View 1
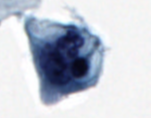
Gynecologic cytology (Pap test).
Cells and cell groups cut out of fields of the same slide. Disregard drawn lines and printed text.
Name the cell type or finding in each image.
Intermediate squamous cell(s). Category: normal cellular component.
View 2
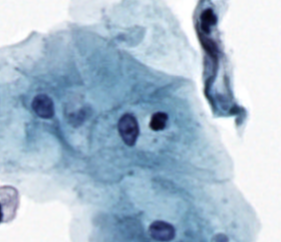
Seen here: intermediate squamous cell(s) (category: normal cellular component).
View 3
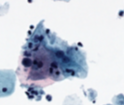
The finding here is squamous cell(s) with repair.
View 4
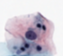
Squamous cell(s) with repair.